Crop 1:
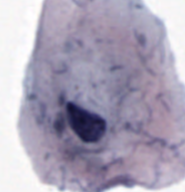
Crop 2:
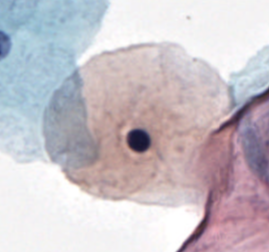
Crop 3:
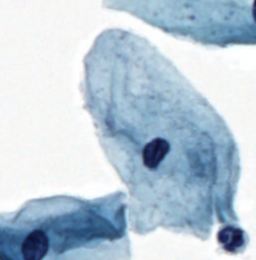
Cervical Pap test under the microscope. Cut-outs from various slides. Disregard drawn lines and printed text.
Crop 1: superficial squamous cell(s)
Crop 2: superficial squamous cell(s)
Crop 3: intermediate squamous cell(s)